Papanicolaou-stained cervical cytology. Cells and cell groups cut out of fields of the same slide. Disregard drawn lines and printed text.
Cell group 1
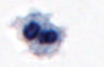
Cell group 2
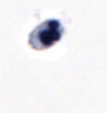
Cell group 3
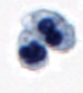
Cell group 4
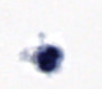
Cell group 1: polymorphonuclear neutrophil(s)
Cell group 2: polymorphonuclear neutrophil(s)
Cell group 3: polymorphonuclear neutrophil(s)
Cell group 4: polymorphonuclear neutrophil(s)